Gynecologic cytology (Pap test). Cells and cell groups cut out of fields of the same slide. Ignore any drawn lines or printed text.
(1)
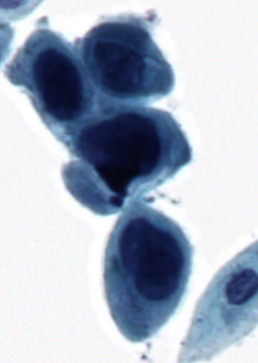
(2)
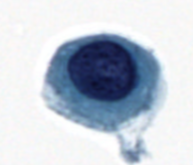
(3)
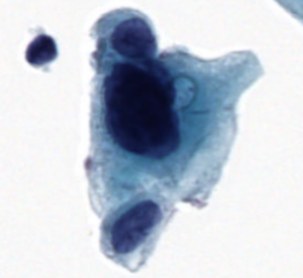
Image 1: high-grade squamous intraepithelial lesion (HSIL)
Image 2: atypical squamous cells, cannot exclude HSIL (ASC-H)
Image 3: high-grade squamous intraepithelial lesion (HSIL)